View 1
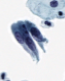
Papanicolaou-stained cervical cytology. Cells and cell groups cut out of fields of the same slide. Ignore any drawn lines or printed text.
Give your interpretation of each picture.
Endocervical cell(s). Category: normal cellular component.
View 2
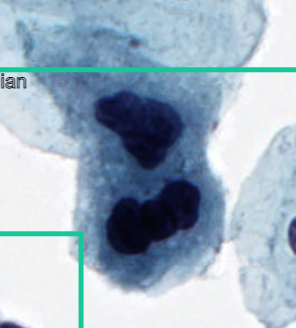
Seen here: ASC-H (category: epithelial cell abnormality, squamous).
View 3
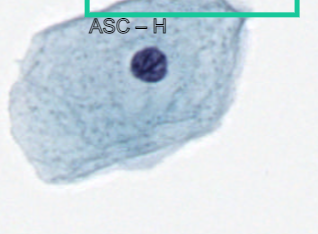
Intermediate squamous cell(s).
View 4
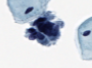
Seen here: endocervical cell(s) (category: normal cellular component).
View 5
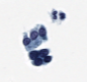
Endocervical cell(s).
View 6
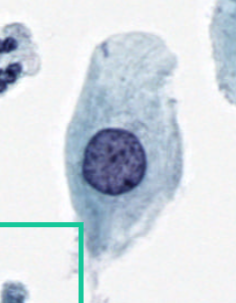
Read as ASC-US.